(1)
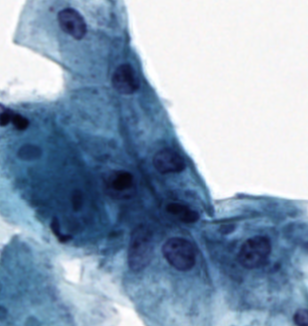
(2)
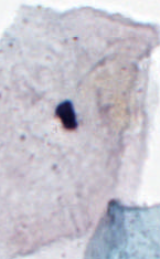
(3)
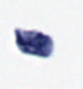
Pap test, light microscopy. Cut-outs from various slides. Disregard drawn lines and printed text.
Image 1: squamous cell(s) with repair
Image 2: superficial squamous cell(s)
Image 3: lymphocyte(s)